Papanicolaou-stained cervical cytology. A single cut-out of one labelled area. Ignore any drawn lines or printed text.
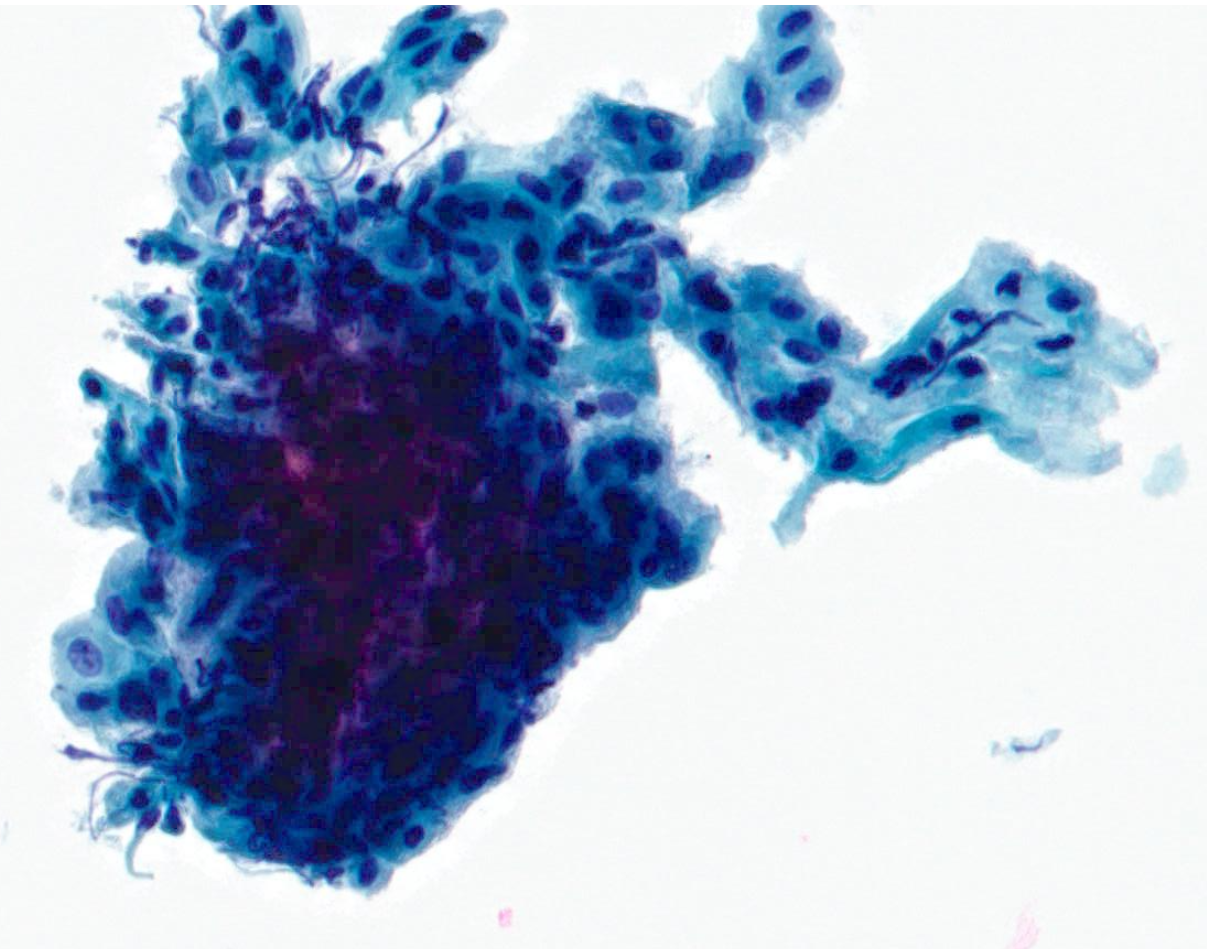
Finding: parabasal cell(s)
Category: normal cellular component